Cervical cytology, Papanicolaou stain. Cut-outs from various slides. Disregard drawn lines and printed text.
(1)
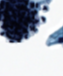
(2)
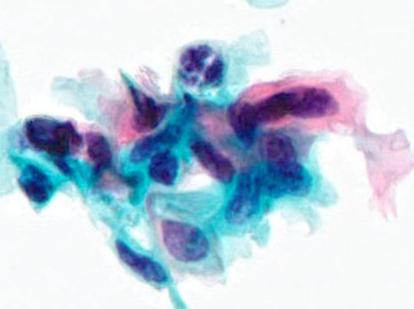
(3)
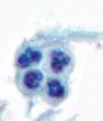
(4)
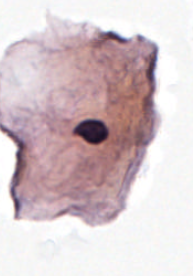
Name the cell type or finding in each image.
Image 1: polymorphonuclear neutrophil(s)
Image 2: HSIL
Image 3: polymorphonuclear neutrophil(s)
Image 4: superficial squamous cell(s)